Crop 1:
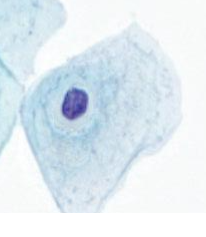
Cervical cytology, Papanicolaou stain.
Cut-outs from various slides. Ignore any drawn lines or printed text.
The finding here is intermediate squamous cell(s).
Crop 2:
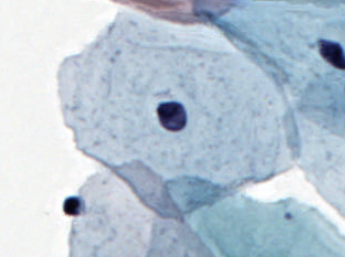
Interpretation: intermediate squamous cell(s).
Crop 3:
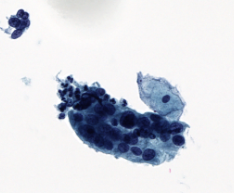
Seen here: HSIL (category: epithelial cell abnormality, squamous).
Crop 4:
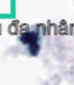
Read as polymorphonuclear neutrophil(s).
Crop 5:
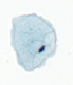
Seen here: superficial squamous cell(s) (category: normal cellular component).